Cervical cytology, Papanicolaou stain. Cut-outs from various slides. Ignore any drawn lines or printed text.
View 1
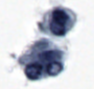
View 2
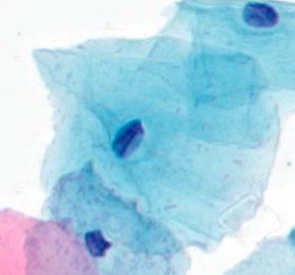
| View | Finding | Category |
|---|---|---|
| 1 | histiocyte(s) | - |
| 2 | intermediate squamous cell(s) | normal cellular component |